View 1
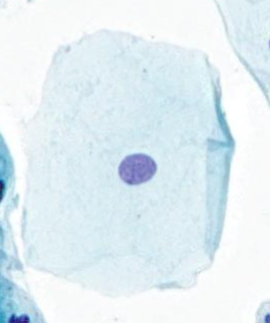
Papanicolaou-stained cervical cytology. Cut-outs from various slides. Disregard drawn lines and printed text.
Read as intermediate squamous cell(s).
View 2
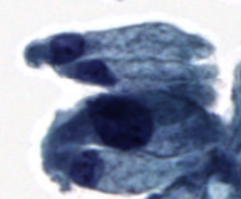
Read as endocervical glandular cell(s).
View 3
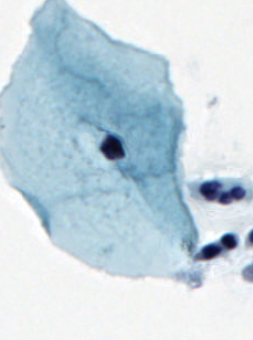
Seen here: superficial squamous cell(s) (category: normal cellular component).
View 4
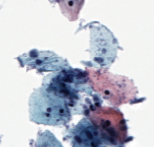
Gardnerella vaginalis (shift in flora suggestive of bacterial vaginosis).
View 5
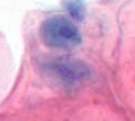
The finding here is Trichomonas vaginalis.
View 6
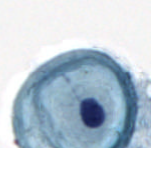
Read as intermediate squamous cell(s).
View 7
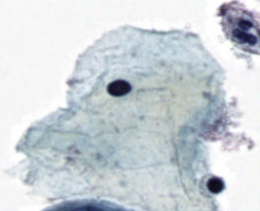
The finding here is superficial squamous cell(s).
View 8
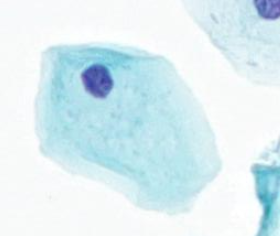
Superficial squamous cell(s). Category: normal cellular component.